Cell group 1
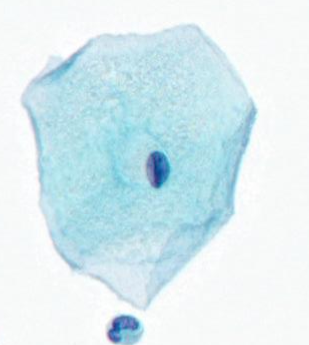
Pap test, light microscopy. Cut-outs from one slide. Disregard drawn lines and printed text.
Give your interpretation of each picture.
Intermediate squamous cell(s). Category: normal cellular component.
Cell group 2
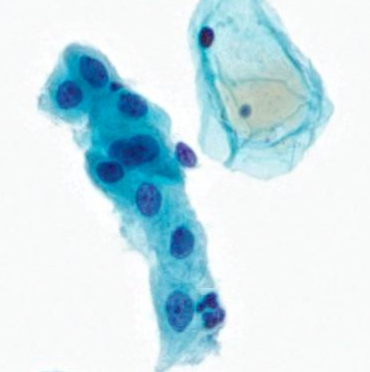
Read as squamous metaplasia.
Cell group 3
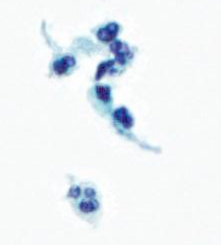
Interpretation: neutrophil(s).
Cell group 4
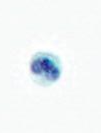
Neutrophil(s).
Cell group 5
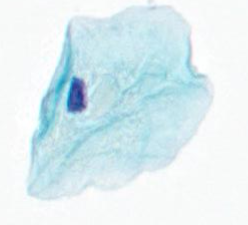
Seen here: intermediate squamous cell(s) (category: normal cellular component).
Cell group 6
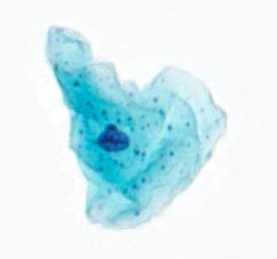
Interpretation: intermediate squamous cell(s).
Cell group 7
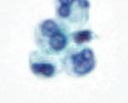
Interpretation: neutrophil(s).
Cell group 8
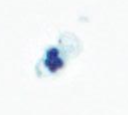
Read as neutrophil(s).